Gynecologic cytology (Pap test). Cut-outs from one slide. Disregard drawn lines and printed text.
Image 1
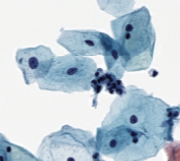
Read as intermediate squamous cell(s).
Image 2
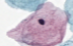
The finding here is superficial squamous cell(s).
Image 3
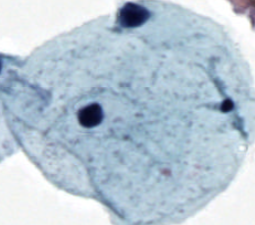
The finding here is intermediate squamous cell(s).
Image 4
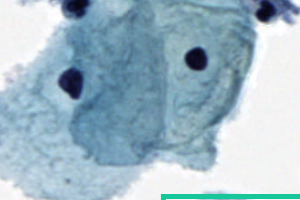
Intermediate squamous cell(s). Category: normal cellular component.